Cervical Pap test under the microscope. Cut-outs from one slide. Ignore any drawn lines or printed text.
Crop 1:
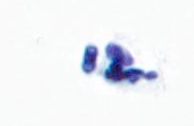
Interpretation: polymorphonuclear neutrophil(s).
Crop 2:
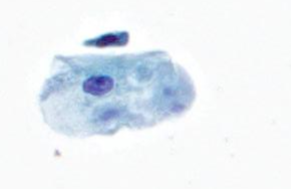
The finding here is Trichomonas vaginalis.
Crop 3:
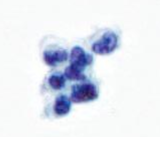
Polymorphonuclear neutrophil(s).
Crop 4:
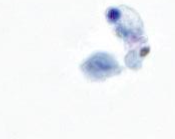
Trichomonas vaginalis.
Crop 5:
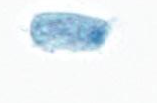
Trichomonas vaginalis.
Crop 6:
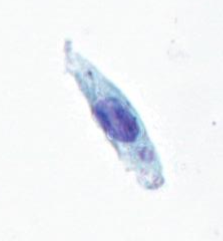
Interpretation: endocervical glandular cell(s).
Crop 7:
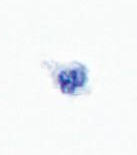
Interpretation: polymorphonuclear neutrophil(s).
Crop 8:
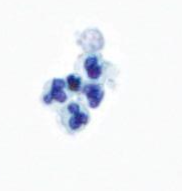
Read as polymorphonuclear neutrophil(s).